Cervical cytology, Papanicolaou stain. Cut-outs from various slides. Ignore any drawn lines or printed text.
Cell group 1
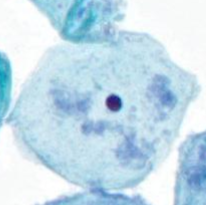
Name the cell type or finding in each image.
Intermediate squamous cell(s).
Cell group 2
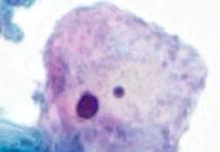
Interpretation: superficial squamous cell(s).
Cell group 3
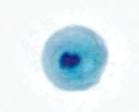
This shows parabasal cell(s).
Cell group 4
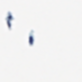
This shows endocervical glandular cell(s).
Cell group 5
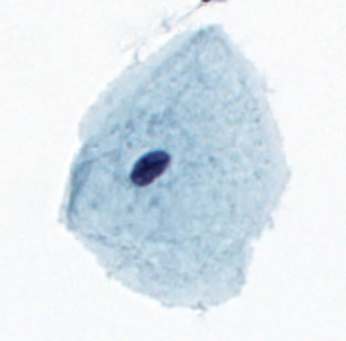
Intermediate squamous cell(s).